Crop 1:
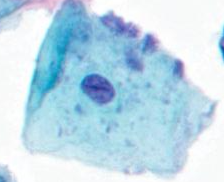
Papanicolaou-stained cervical cytology.
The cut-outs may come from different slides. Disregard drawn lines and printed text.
Seen here: intermediate squamous cell(s) (category: normal cellular component).
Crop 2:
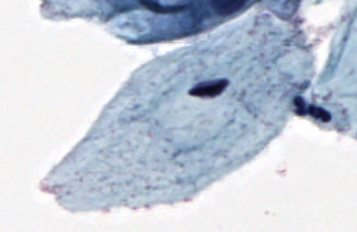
The finding here is superficial squamous cell(s).
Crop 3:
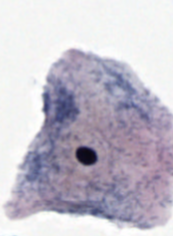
Superficial squamous cell(s). Category: normal cellular component.
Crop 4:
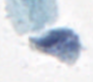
Trichomonas vaginalis.